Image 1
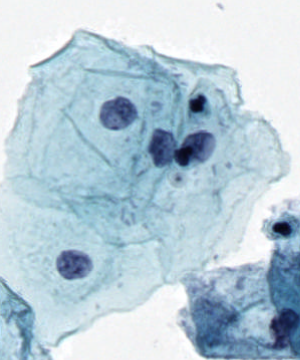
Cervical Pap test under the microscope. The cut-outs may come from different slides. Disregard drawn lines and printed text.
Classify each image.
Seen here: intermediate squamous cell(s) (category: normal cellular component).
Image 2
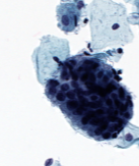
Read as ASC-US.
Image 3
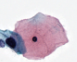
Seen here: superficial squamous cell(s) (category: normal cellular component).
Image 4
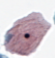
Interpretation: superficial squamous cell(s).
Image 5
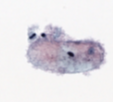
The finding here is superficial squamous cell(s).
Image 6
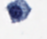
Read as atypical squamous cells, cannot exclude HSIL (ASC-H).
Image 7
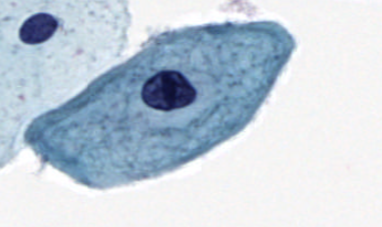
Interpretation: intermediate squamous cell(s).
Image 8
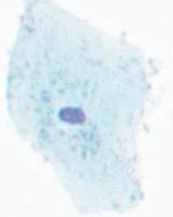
Read as superficial squamous cell(s).